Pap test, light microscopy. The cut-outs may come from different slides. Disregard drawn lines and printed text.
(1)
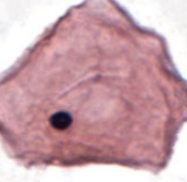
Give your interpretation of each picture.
Superficial squamous cell(s). Category: normal cellular component.
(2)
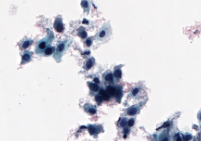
This shows high-grade squamous intraepithelial lesion (HSIL).
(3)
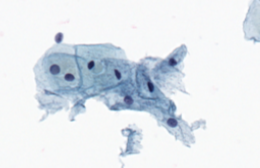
Intermediate squamous cell(s). Category: normal cellular component.